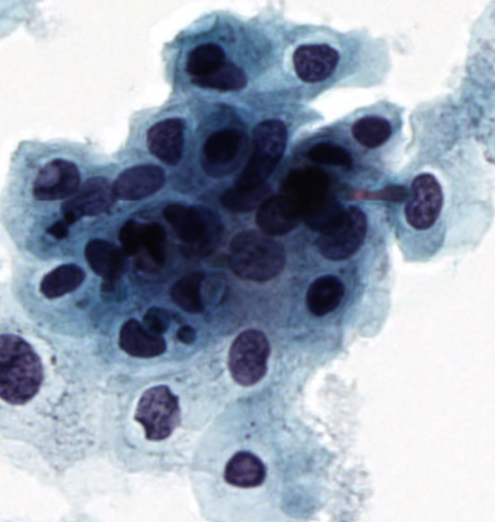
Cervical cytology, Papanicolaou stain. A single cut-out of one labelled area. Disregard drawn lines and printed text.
LSIL. Category: epithelial cell abnormality, squamous.